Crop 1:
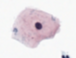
Pap test, light microscopy.
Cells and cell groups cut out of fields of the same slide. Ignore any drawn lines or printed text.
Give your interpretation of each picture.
Seen here: superficial squamous cell(s) (category: normal cellular component).
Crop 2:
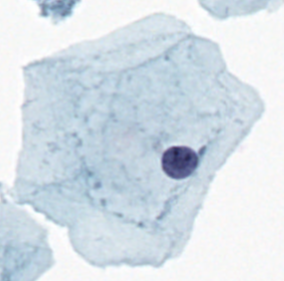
Read as intermediate squamous cell(s).
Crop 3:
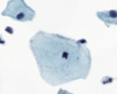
This shows superficial squamous cell(s).
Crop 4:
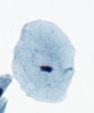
Superficial squamous cell(s).
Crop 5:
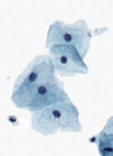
Read as intermediate squamous cell(s).
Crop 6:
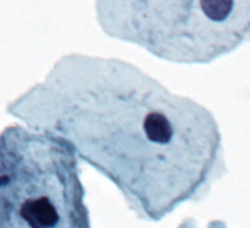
Intermediate squamous cell(s).
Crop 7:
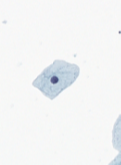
Interpretation: superficial squamous cell(s).
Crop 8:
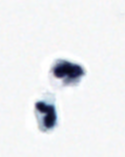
Neutrophil(s).